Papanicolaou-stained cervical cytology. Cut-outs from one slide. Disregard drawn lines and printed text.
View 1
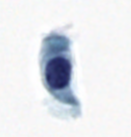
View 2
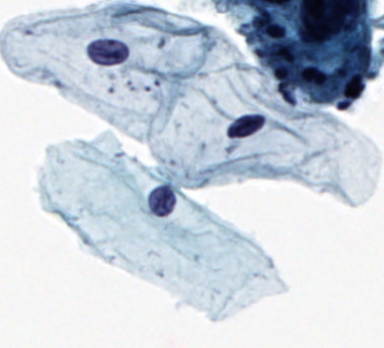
View 1: endocervical cell(s)
View 2: intermediate squamous cell(s)